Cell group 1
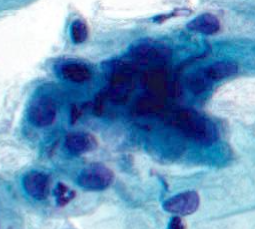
Gynecologic cytology (Pap test).
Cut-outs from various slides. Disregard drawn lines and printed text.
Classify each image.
Endocervical cell(s). Category: normal cellular component.
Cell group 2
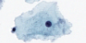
Superficial squamous cell(s). Category: normal cellular component.
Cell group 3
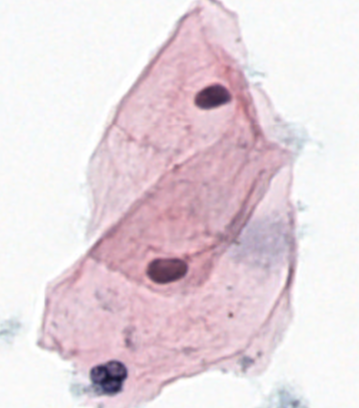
Seen here: superficial squamous cell(s) (category: normal cellular component).
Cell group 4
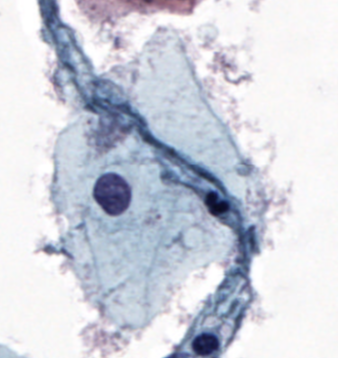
Interpretation: intermediate squamous cell(s).